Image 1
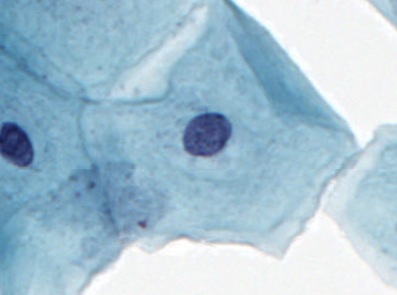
Pap test, light microscopy.
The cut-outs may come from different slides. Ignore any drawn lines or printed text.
Intermediate squamous cell(s).
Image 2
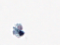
Neutrophil(s).
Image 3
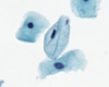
Intermediate squamous cell(s). Category: normal cellular component.
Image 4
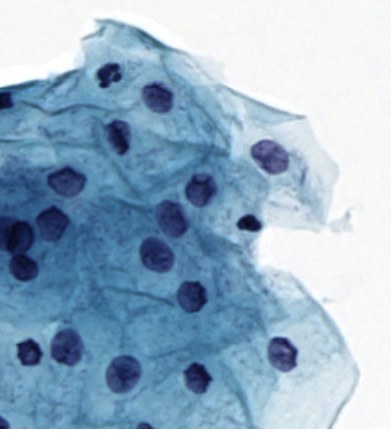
The finding here is intermediate squamous cell(s).
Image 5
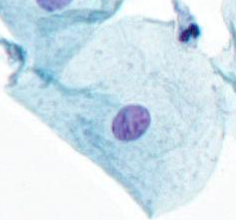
The finding here is intermediate squamous cell(s).